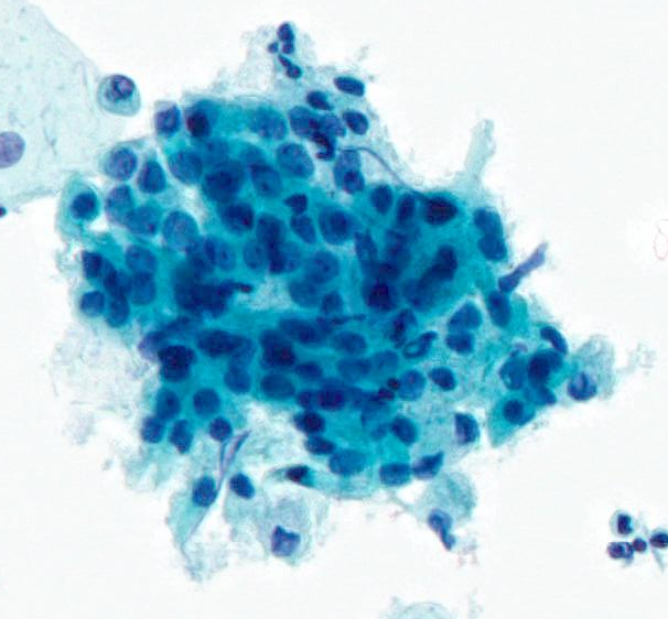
Gynecologic cytology (Pap test).
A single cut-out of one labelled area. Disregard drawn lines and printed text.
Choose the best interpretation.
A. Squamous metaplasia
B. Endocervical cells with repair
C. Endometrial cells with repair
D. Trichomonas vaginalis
A. Squamous metaplasia